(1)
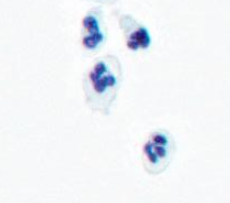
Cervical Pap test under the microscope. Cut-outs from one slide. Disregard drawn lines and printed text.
Interpretation: polymorphonuclear neutrophil(s).
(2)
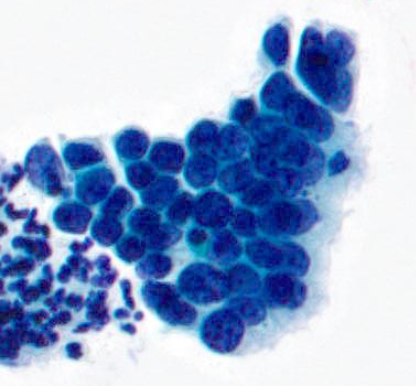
This shows atypical endocervical cells, not otherwise specified.
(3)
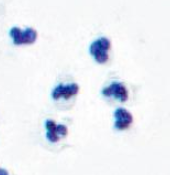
Read as polymorphonuclear neutrophil(s).